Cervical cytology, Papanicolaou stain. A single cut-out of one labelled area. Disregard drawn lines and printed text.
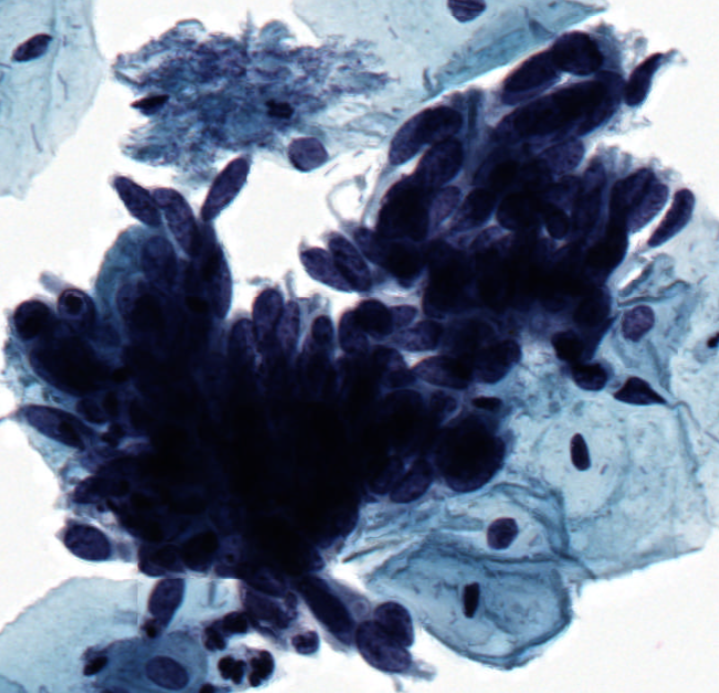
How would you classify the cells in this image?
Adenocarcinoma, not otherwise specified.